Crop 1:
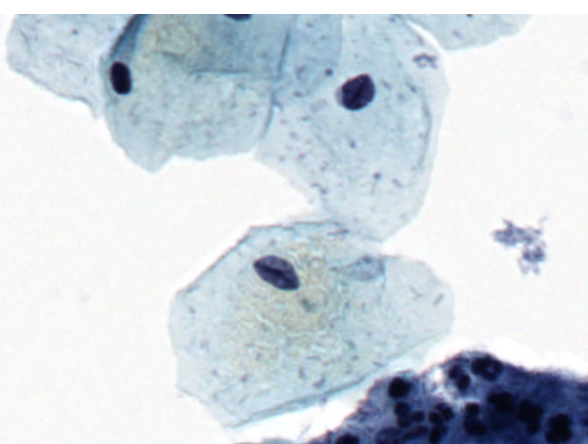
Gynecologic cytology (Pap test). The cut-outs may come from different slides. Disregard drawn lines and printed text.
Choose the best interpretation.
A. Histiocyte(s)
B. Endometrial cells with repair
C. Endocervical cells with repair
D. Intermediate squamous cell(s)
D. Intermediate squamous cell(s)
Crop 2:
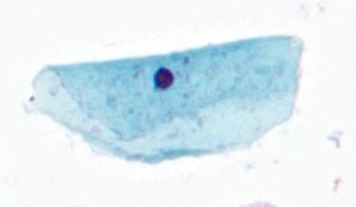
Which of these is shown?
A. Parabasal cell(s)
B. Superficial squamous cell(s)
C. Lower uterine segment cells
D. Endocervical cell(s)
B. Superficial squamous cell(s)
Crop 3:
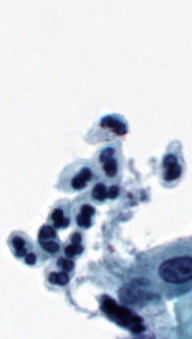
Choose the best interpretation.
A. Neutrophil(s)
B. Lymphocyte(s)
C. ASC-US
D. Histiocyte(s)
A. Neutrophil(s)